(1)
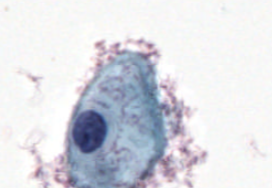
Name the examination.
Cervical Pap test under the microscope.
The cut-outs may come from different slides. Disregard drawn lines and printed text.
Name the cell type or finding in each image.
Intermediate squamous cell(s). Category: normal cellular component.
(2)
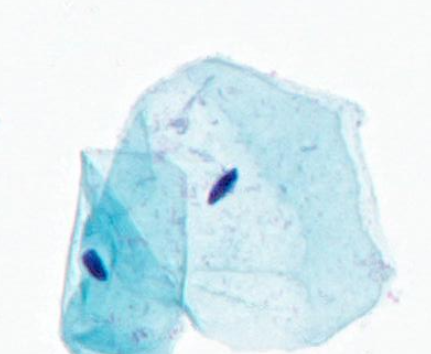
Superficial squamous cell(s). Category: normal cellular component.
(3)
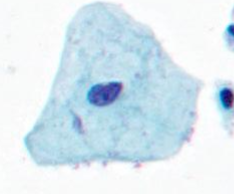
Intermediate squamous cell(s). Category: normal cellular component.